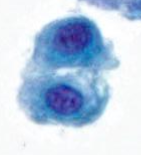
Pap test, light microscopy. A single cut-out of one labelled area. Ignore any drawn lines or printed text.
Finding: parabasal cell(s)
Category: normal cellular component